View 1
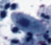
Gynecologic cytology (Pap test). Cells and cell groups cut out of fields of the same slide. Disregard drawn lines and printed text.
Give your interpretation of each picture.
Interpretation: squamous metaplasia.
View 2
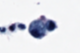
Seen here: ASC-H (category: epithelial cell abnormality, squamous).
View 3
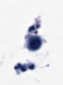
ASC-H. Category: epithelial cell abnormality, squamous.
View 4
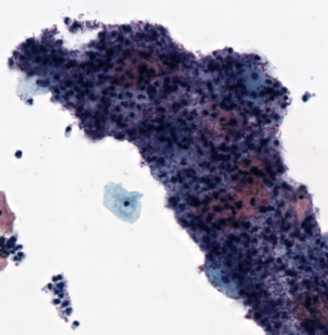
Polymorphonuclear neutrophil(s).
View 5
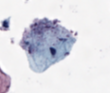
This shows shift in flora suggestive of bacterial vaginosis.
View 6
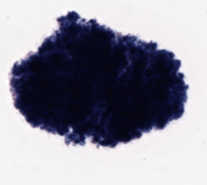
Read as bacteria morphologically consistent with Actinomyces spp.